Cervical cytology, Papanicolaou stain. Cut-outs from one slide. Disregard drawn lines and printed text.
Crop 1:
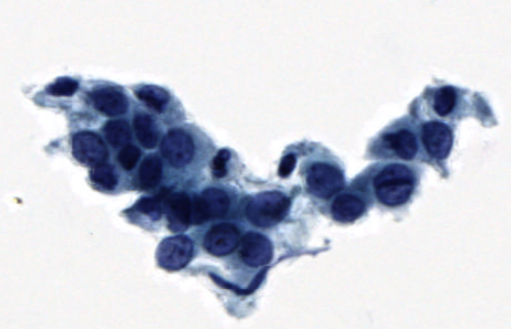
{"finding": "endocervical cell(s)", "category": "normal cellular component"}
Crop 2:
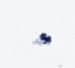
{"finding": "neutrophil(s)"}
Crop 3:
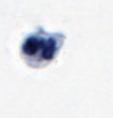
{"finding": "neutrophil(s)"}
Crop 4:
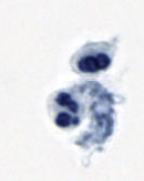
{"finding": "neutrophil(s)"}